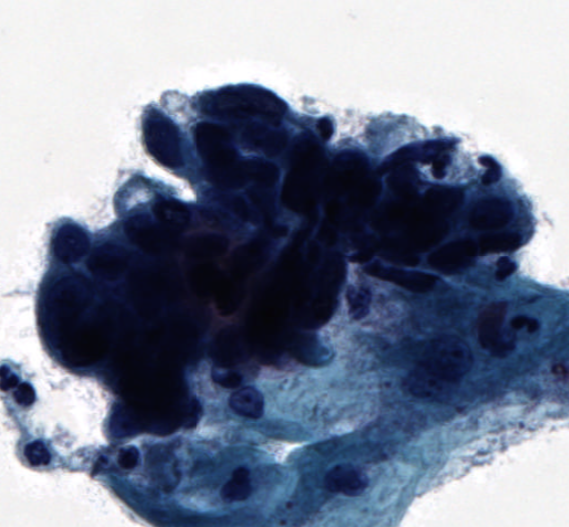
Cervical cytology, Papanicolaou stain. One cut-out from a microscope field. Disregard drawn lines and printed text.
{"finding": "ASC-H", "category": "epithelial cell abnormality, squamous"}